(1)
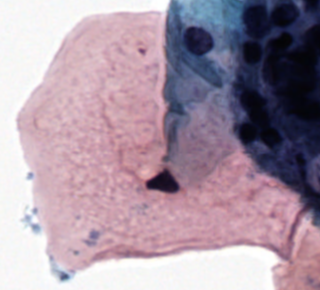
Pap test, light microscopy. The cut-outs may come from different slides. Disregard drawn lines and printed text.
Seen here: superficial squamous cell(s) (category: normal cellular component).
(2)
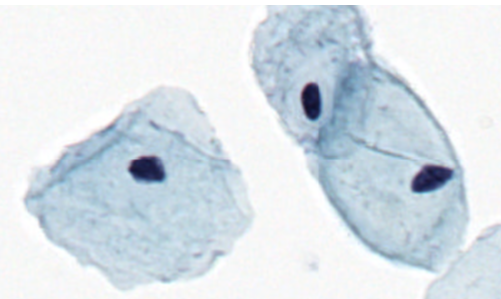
Interpretation: superficial squamous cell(s).
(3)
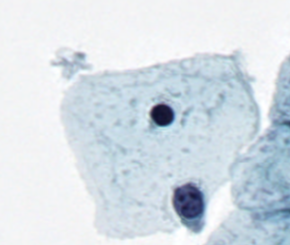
The finding here is superficial squamous cell(s).
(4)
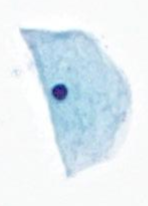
This shows superficial squamous cell(s).